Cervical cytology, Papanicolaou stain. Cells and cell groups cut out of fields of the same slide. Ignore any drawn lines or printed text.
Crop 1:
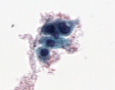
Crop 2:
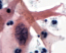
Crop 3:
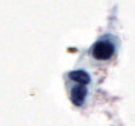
Crop 1: ASC-H
Crop 2: ASC-H
Crop 3: ASC-H